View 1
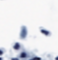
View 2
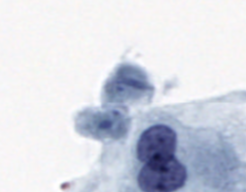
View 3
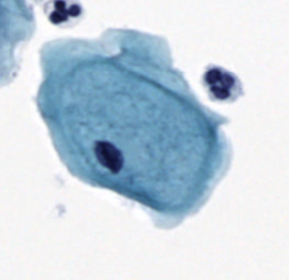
Pap test, light microscopy.
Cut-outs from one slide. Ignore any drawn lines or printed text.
View 1: Trichomonas vaginalis
View 2: Trichomonas vaginalis
View 3: superficial squamous cell(s)